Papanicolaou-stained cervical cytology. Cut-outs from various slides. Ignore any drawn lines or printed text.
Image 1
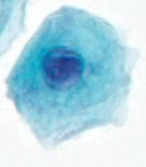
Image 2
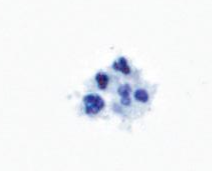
Image 1: intermediate squamous cell(s)
Image 2: neutrophil(s)